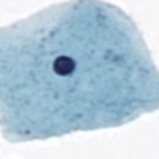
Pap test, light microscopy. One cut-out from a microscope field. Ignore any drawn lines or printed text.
Seen here: superficial squamous cell(s) (category: normal cellular component).